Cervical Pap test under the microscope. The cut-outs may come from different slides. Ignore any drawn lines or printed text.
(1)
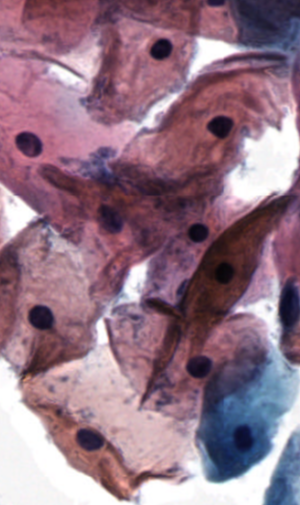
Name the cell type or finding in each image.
Read as superficial squamous cell(s).
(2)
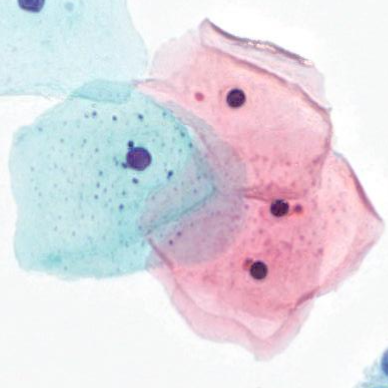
The finding here is superficial squamous cell(s).
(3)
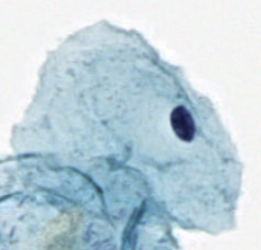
Intermediate squamous cell(s).
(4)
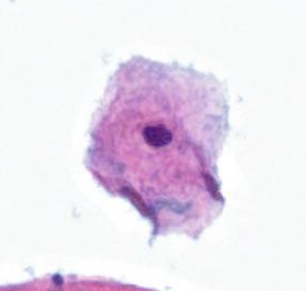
The finding here is superficial squamous cell(s).